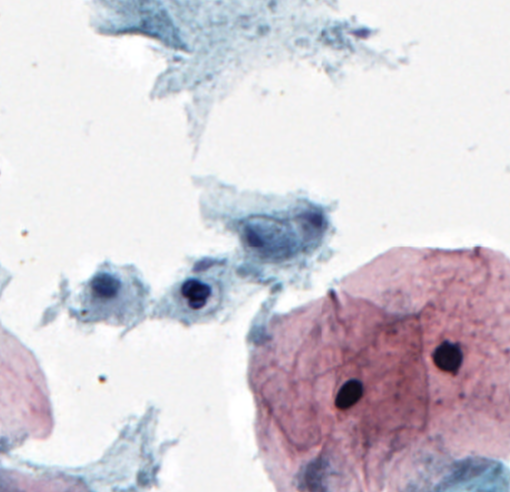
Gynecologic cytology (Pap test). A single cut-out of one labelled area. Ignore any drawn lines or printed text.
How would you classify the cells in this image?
This shows Trichomonas vaginalis.